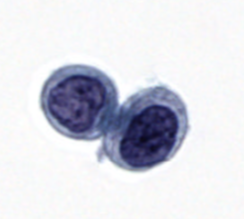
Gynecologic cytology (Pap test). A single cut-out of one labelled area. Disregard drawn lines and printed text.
Seen here: HSIL (category: epithelial cell abnormality, squamous).